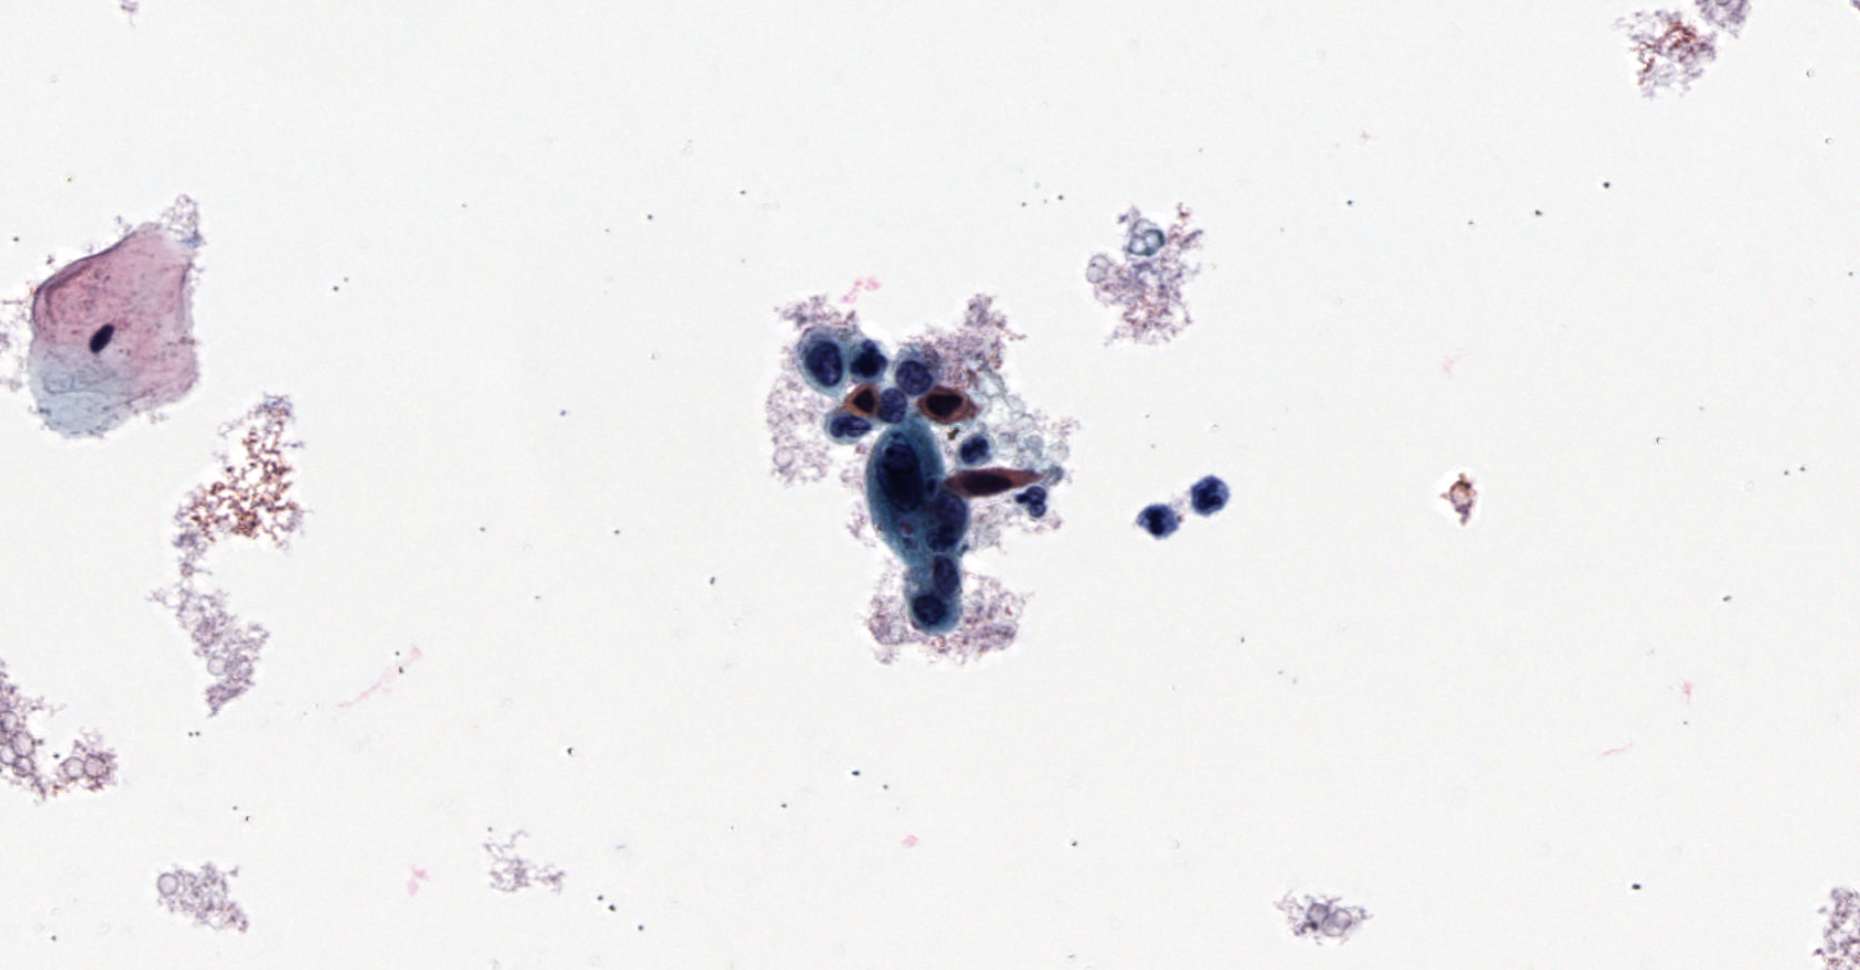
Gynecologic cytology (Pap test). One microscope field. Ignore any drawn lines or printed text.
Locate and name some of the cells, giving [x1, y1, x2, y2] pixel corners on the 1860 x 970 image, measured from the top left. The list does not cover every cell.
Superficial squamous cell(s) at [16, 135, 287, 561]
Squamous cell carcinoma (SCC) at [593, 190, 1321, 769]